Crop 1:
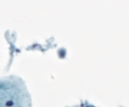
Gynecologic cytology (Pap test).
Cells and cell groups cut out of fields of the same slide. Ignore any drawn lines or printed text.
This shows Trichomonas vaginalis.
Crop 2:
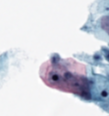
Trichomonas vaginalis. Category: organism.
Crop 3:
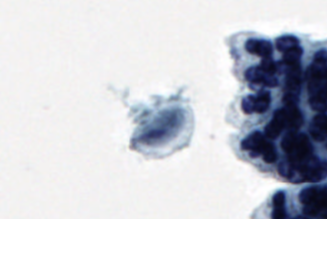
Read as Trichomonas vaginalis.